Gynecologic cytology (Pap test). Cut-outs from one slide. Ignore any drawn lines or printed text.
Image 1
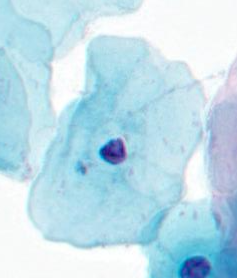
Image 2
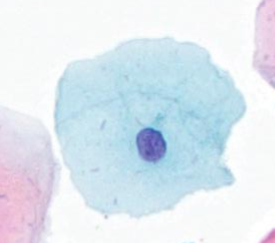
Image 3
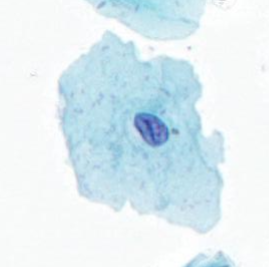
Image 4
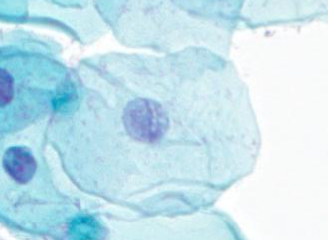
Image 1: intermediate squamous cell(s)
Image 2: intermediate squamous cell(s)
Image 3: intermediate squamous cell(s)
Image 4: intermediate squamous cell(s)